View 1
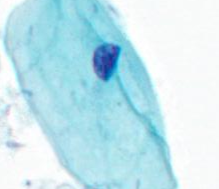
Cervical cytology, Papanicolaou stain.
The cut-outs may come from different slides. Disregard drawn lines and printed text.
Interpretation: intermediate squamous cell(s).
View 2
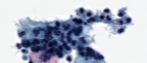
The finding here is neutrophil(s).
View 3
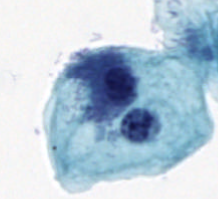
Interpretation: intermediate squamous cell(s).
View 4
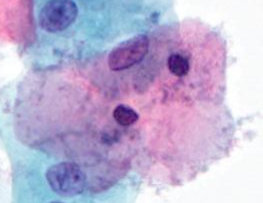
Read as low-grade squamous intraepithelial lesion (LSIL).
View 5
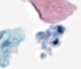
Seen here: Trichomonas vaginalis (category: organism).
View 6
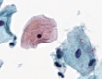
Superficial squamous cell(s). Category: normal cellular component.